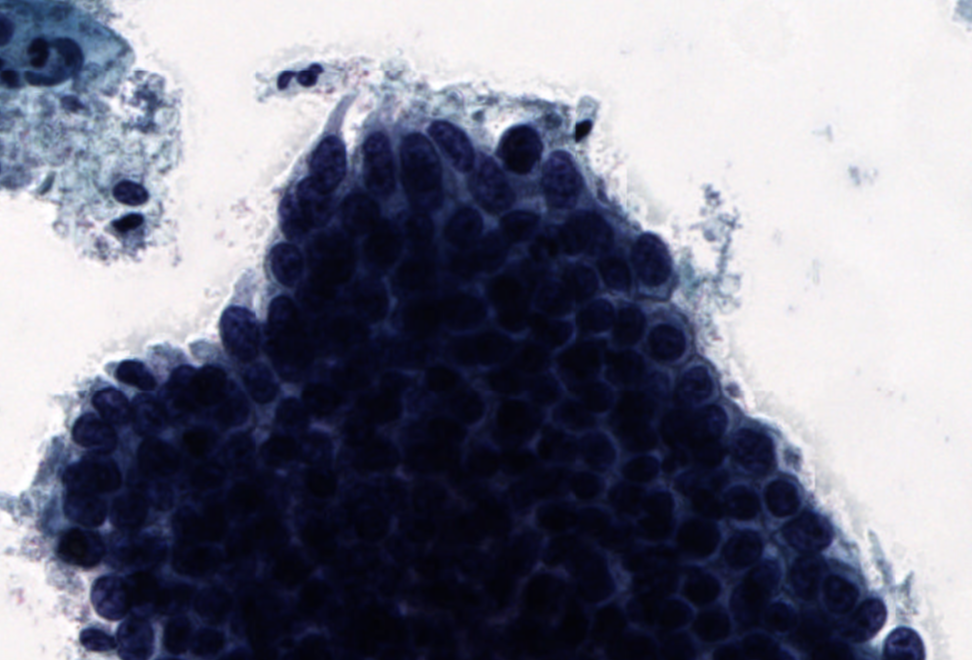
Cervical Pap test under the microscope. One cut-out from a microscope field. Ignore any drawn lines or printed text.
Finding: adenocarcinoma in situ (AIS)
Category: epithelial cell abnormality, glandular